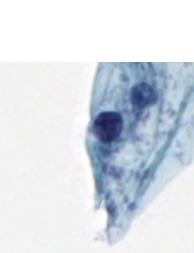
Cervical cytology, Papanicolaou stain.
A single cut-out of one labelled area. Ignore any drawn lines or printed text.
Intermediate squamous cell(s). Category: normal cellular component.